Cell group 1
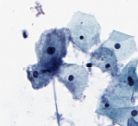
Gynecologic cytology (Pap test).
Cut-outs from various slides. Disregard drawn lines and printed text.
Gardnerella vaginalis (shift in flora suggestive of bacterial vaginosis).
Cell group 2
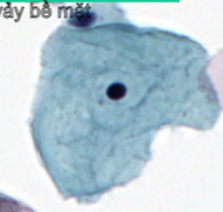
Interpretation: superficial squamous cell(s).
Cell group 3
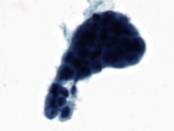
Endometrial cells.
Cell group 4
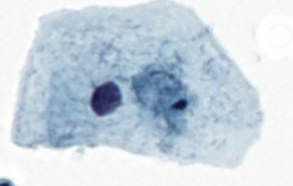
Read as intermediate squamous cell(s).
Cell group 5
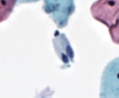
Read as endocervical glandular cell(s).
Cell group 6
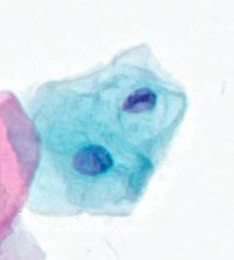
Read as intermediate squamous cell(s).
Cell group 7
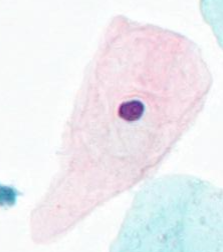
The finding here is superficial squamous cell(s).
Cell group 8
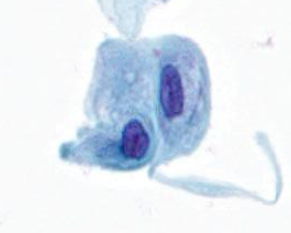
This shows ASC-US.